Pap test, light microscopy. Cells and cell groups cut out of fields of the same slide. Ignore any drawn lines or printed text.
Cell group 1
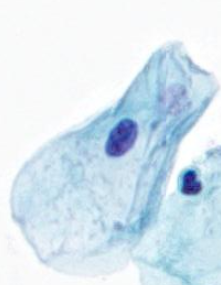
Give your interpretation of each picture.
The finding here is intermediate squamous cell(s).
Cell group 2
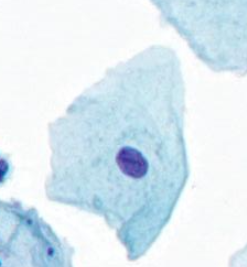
Seen here: intermediate squamous cell(s) (category: normal cellular component).
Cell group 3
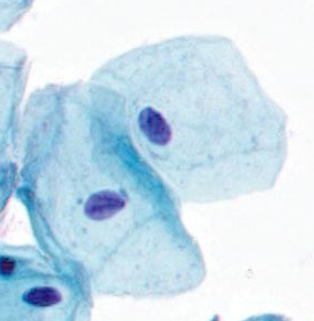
The finding here is intermediate squamous cell(s).
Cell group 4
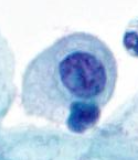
ASC-H. Category: epithelial cell abnormality, squamous.
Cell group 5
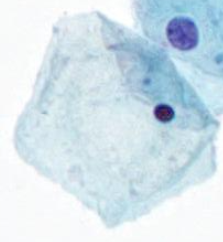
Interpretation: superficial squamous cell(s).
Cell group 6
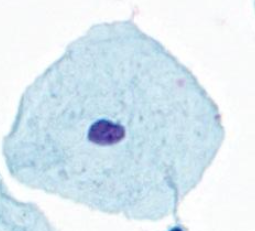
Seen here: intermediate squamous cell(s) (category: normal cellular component).